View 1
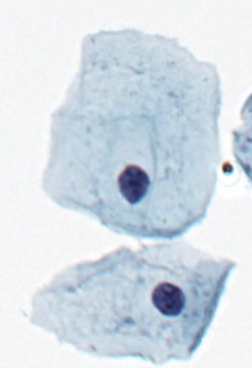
Pap test, light microscopy.
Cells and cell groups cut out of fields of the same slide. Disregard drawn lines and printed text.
{"finding": "intermediate squamous cell(s)", "category": "normal cellular component"}
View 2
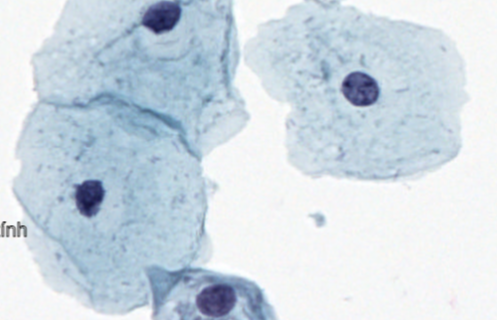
{"finding": "intermediate squamous cell(s)", "category": "normal cellular component"}
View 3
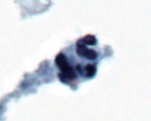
{"finding": "neutrophil(s)"}
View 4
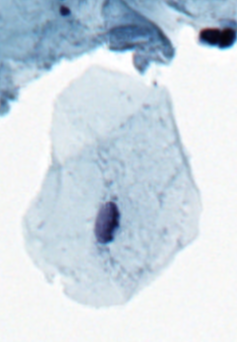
{"finding": "superficial squamous cell(s)", "category": "normal cellular component"}
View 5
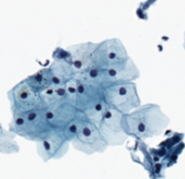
{"finding": "superficial squamous cell(s)", "category": "normal cellular component"}
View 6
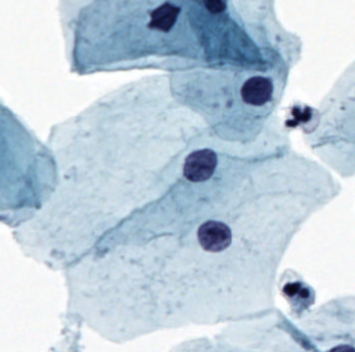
{"finding": "intermediate squamous cell(s)", "category": "normal cellular component"}